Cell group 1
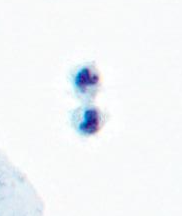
Cervical Pap test under the microscope.
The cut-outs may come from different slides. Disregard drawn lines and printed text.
Read as neutrophil(s).
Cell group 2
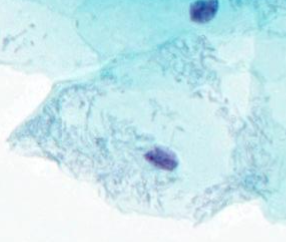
Seen here: intermediate squamous cell(s) (category: normal cellular component).